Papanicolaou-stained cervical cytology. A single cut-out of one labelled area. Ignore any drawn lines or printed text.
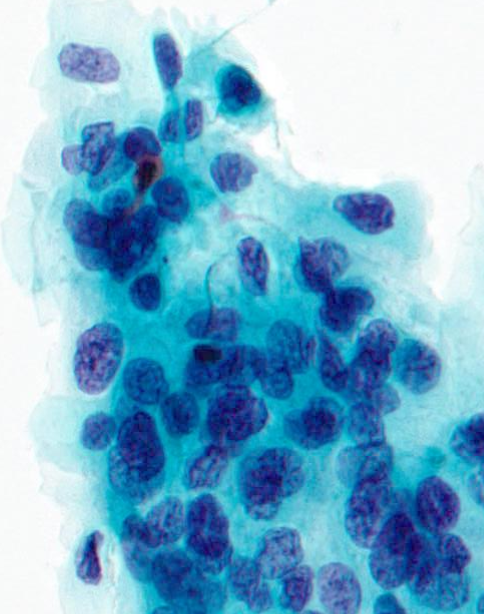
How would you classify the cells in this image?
This shows atypical squamous cells, cannot exclude HSIL (ASC-H).